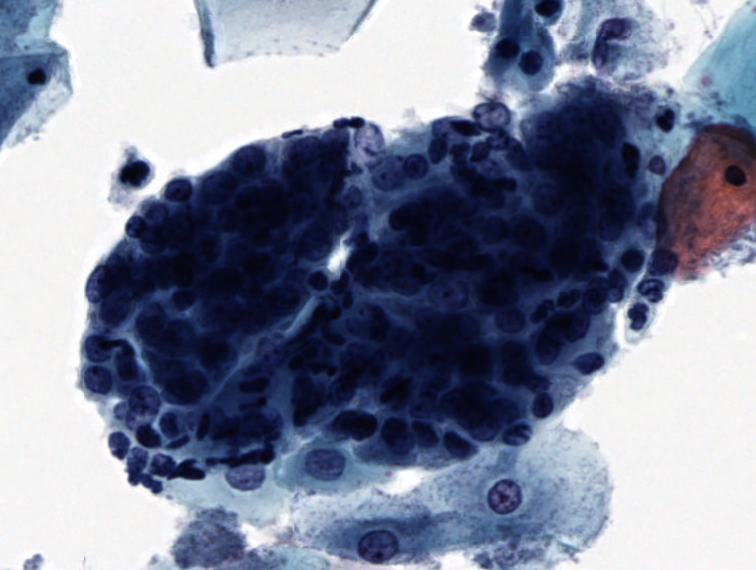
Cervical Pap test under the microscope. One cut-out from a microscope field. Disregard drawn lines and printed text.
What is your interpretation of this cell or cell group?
Interpretation: endometrial cells.